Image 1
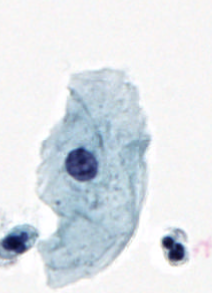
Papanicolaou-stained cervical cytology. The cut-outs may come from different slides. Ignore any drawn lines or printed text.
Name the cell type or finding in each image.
The finding here is intermediate squamous cell(s).
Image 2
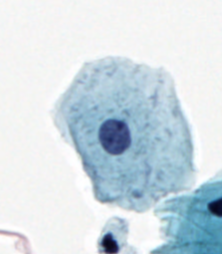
Intermediate squamous cell(s). Category: normal cellular component.
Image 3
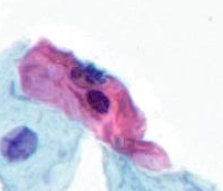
Seen here: superficial squamous cell(s) (category: normal cellular component).
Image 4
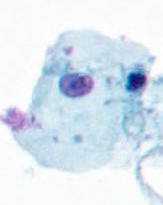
This shows intermediate squamous cell(s).
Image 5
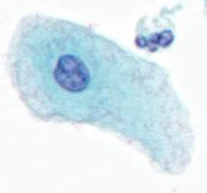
Intermediate squamous cell(s). Category: normal cellular component.